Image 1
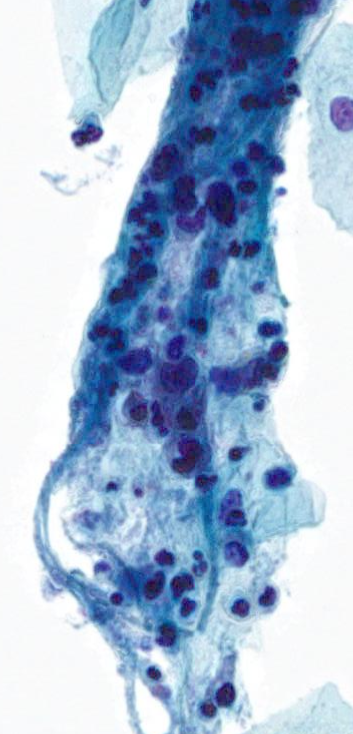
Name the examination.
Papanicolaou-stained cervical cytology.
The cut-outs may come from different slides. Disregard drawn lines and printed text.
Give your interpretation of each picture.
Seen here: atypical squamous cells of undetermined significance (ASC-US) (category: epithelial cell abnormality, squamous).
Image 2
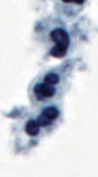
Read as neutrophil(s).